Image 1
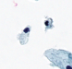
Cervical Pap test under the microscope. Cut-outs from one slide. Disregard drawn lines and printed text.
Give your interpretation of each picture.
Interpretation: neutrophil(s).
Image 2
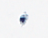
This shows neutrophil(s).
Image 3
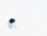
The finding here is neutrophil(s).
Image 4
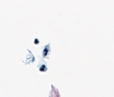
Neutrophil(s).